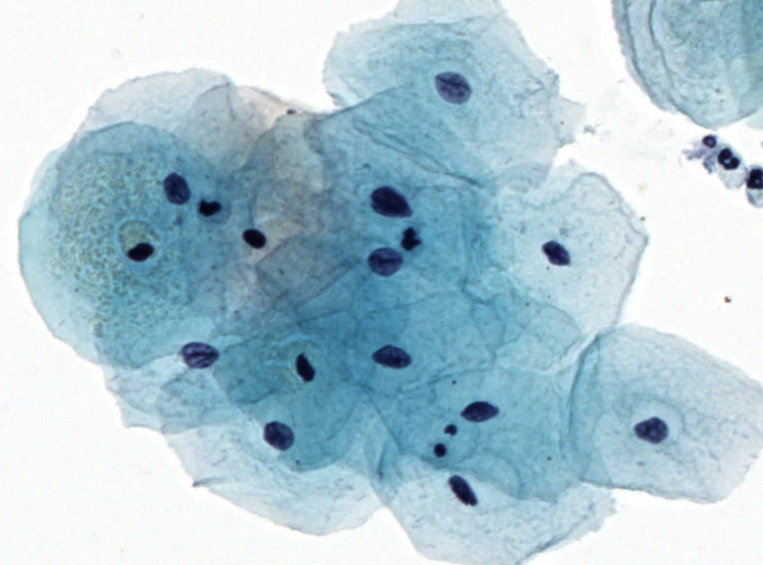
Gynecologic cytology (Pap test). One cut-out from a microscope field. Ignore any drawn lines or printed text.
The finding here is superficial squamous cell(s).